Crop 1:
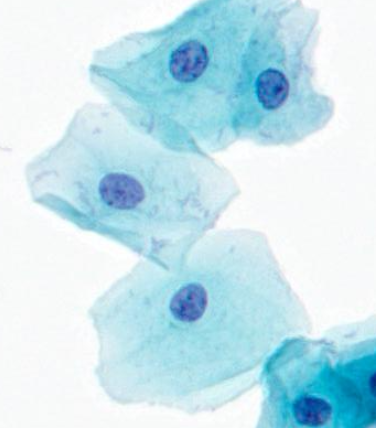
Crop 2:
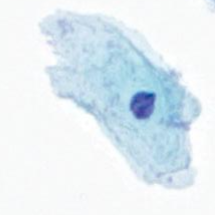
Pap test, light microscopy.
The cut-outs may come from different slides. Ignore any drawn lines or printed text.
Crop 1: intermediate squamous cell(s)
Crop 2: intermediate squamous cell(s)